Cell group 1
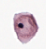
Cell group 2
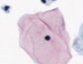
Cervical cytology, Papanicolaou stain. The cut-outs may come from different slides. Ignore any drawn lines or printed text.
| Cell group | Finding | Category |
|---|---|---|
| 1 | superficial squamous cell(s) | normal cellular component |
| 2 | superficial squamous cell(s) | normal cellular component |